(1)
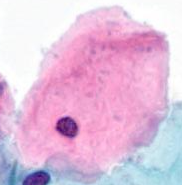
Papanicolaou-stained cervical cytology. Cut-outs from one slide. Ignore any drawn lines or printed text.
Interpretation: superficial squamous cell(s).
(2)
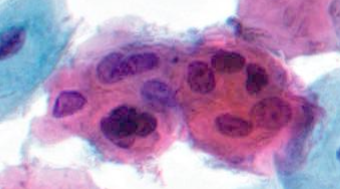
The finding here is low-grade squamous intraepithelial lesion (LSIL).
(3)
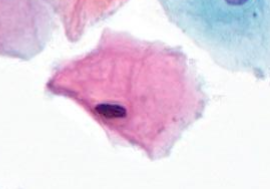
Superficial squamous cell(s).
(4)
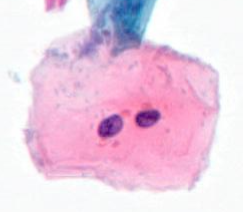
Atypical squamous cells of undetermined significance (ASC-US). Category: epithelial cell abnormality, squamous.